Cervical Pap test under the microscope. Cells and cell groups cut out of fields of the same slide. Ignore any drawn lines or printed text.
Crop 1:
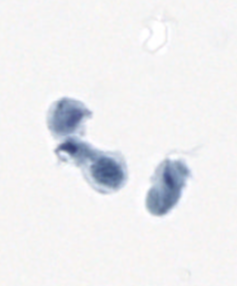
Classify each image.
Seen here: Trichomonas vaginalis (category: organism).
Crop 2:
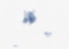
Read as Trichomonas vaginalis.
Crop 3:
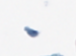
Seen here: Trichomonas vaginalis (category: organism).
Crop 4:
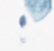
Seen here: Trichomonas vaginalis (category: organism).